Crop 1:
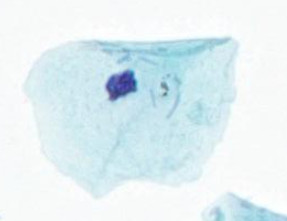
Cervical cytology, Papanicolaou stain.
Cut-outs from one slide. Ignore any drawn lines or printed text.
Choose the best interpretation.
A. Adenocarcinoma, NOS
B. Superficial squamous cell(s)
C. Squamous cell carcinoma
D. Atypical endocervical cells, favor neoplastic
B. Superficial squamous cell(s)
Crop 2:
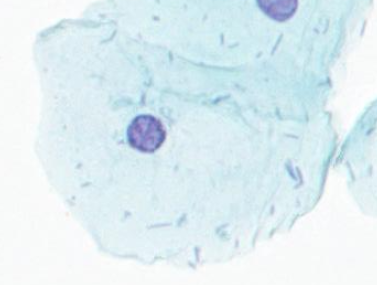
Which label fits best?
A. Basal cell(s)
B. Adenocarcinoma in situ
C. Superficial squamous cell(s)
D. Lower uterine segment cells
C. Superficial squamous cell(s)
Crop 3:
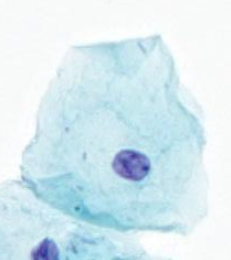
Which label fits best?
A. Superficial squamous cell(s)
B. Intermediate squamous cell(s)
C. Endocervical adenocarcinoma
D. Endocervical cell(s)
A. Superficial squamous cell(s)